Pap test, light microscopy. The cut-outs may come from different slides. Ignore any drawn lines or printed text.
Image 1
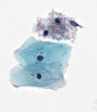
This shows superficial squamous cell(s).
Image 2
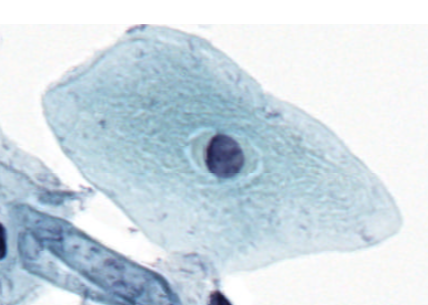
Read as superficial squamous cell(s).
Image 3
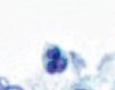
This shows neutrophil(s).
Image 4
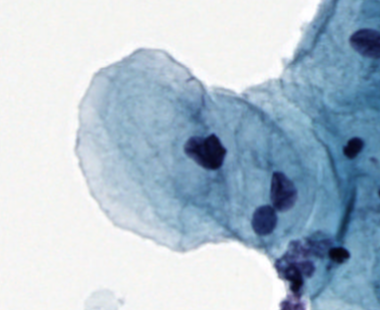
Intermediate squamous cell(s). Category: normal cellular component.
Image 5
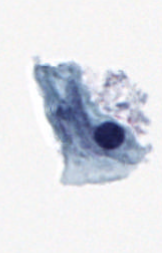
The finding here is intermediate squamous cell(s).
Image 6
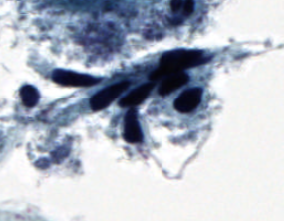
Interpretation: squamous cell carcinoma.
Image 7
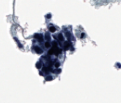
High-grade squamous intraepithelial lesion (HSIL).
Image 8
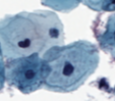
Intermediate squamous cell(s).